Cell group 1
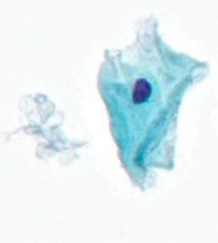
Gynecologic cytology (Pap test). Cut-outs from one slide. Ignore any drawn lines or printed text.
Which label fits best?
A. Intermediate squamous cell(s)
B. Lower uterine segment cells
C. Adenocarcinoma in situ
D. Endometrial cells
A. Intermediate squamous cell(s)
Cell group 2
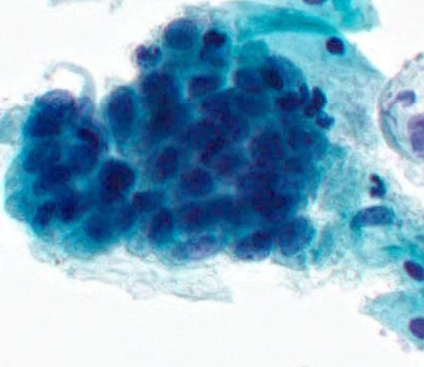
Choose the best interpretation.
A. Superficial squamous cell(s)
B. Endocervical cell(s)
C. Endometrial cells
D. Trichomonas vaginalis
B. Endocervical cell(s)
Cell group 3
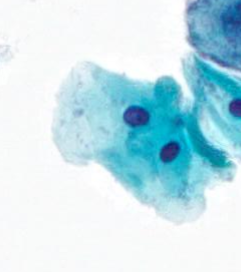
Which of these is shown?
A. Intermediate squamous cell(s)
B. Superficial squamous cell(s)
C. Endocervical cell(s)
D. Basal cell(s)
B. Superficial squamous cell(s)